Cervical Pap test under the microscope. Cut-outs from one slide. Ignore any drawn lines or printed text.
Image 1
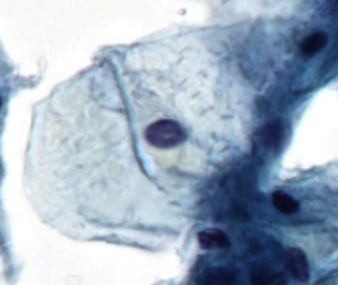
Read as intermediate squamous cell(s).
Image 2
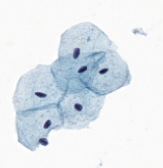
Seen here: superficial squamous cell(s) (category: normal cellular component).